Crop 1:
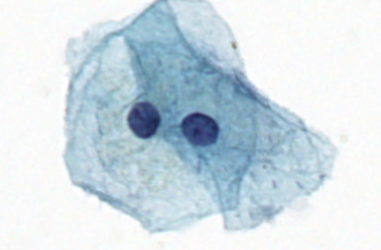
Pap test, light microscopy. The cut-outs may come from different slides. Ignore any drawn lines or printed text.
{"finding": "intermediate squamous cell(s)", "category": "normal cellular component"}
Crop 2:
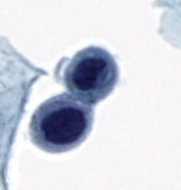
{"finding": "parabasal cell(s)", "category": "normal cellular component"}
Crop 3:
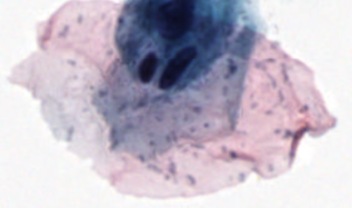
{"finding": "superficial squamous cell(s)", "category": "normal cellular component"}